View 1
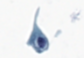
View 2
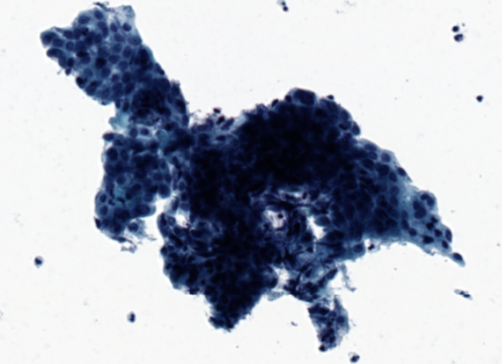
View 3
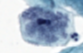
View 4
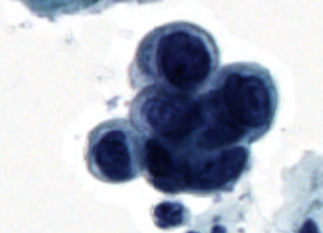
Cervical cytology, Papanicolaou stain.
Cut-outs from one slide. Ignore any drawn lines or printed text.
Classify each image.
View 1: squamous metaplasia
View 2: HSIL
View 3: Gardnerella vaginalis (shift in flora suggestive of bacterial vaginosis)
View 4: HSIL